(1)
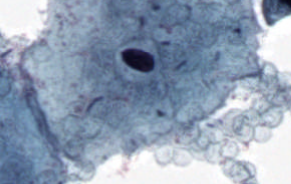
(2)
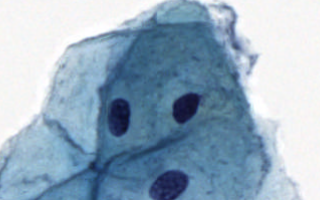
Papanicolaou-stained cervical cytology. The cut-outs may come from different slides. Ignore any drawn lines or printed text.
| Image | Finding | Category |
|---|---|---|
| 1 | intermediate squamous cell(s) | normal cellular component |
| 2 | intermediate squamous cell(s) | normal cellular component |